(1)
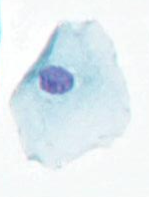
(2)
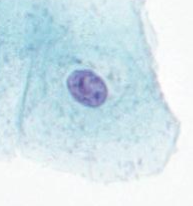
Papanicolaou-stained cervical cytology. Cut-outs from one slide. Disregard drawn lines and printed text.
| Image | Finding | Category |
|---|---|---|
| 1 | intermediate squamous cell(s) | normal cellular component |
| 2 | intermediate squamous cell(s) | normal cellular component |